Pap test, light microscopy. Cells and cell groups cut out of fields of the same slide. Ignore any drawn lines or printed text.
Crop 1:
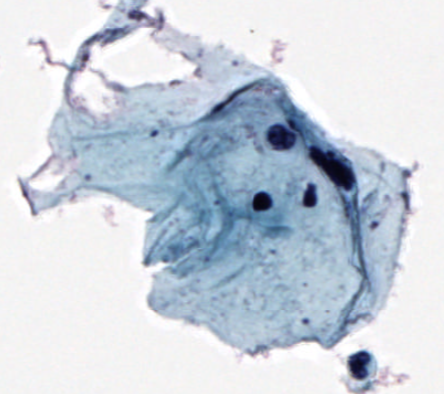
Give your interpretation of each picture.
Seen here: intermediate squamous cell(s) (category: normal cellular component).
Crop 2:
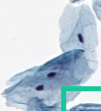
Read as intermediate squamous cell(s).
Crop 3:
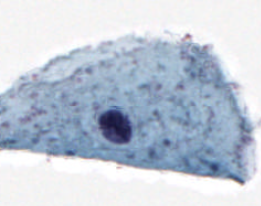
Seen here: intermediate squamous cell(s) (category: normal cellular component).